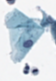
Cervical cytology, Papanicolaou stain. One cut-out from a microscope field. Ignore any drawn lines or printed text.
Intermediate squamous cell(s).